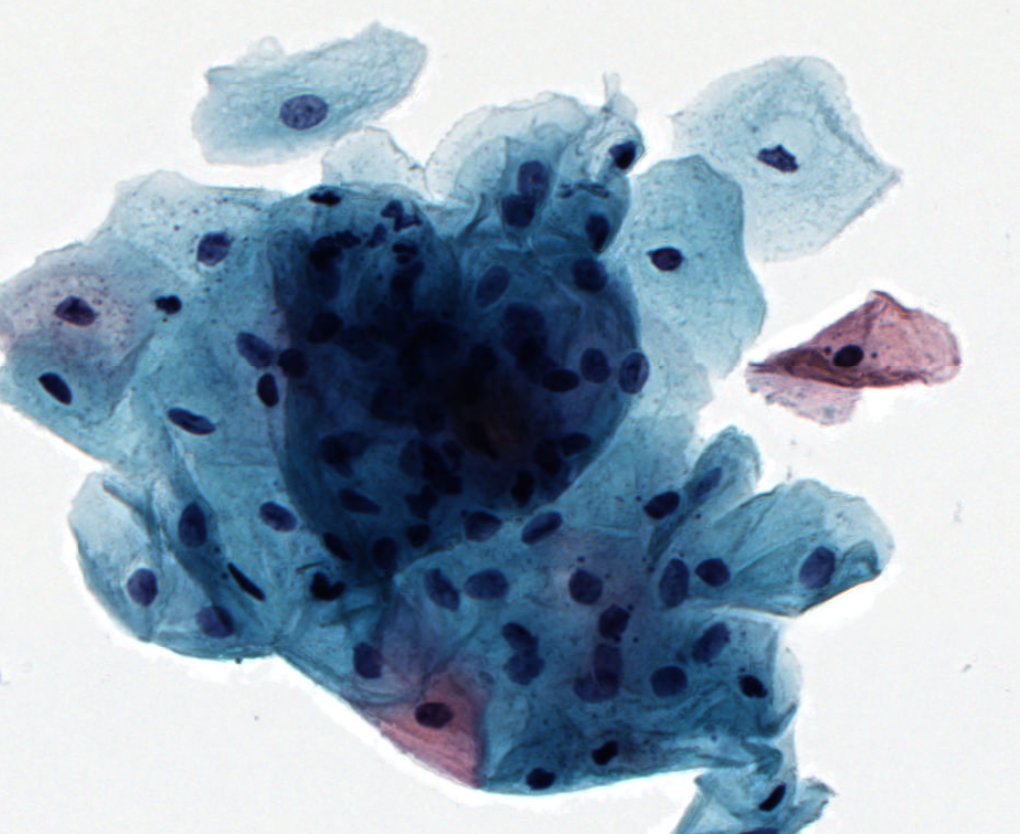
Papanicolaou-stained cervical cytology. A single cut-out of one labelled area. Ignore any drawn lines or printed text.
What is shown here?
Intermediate squamous cell(s).